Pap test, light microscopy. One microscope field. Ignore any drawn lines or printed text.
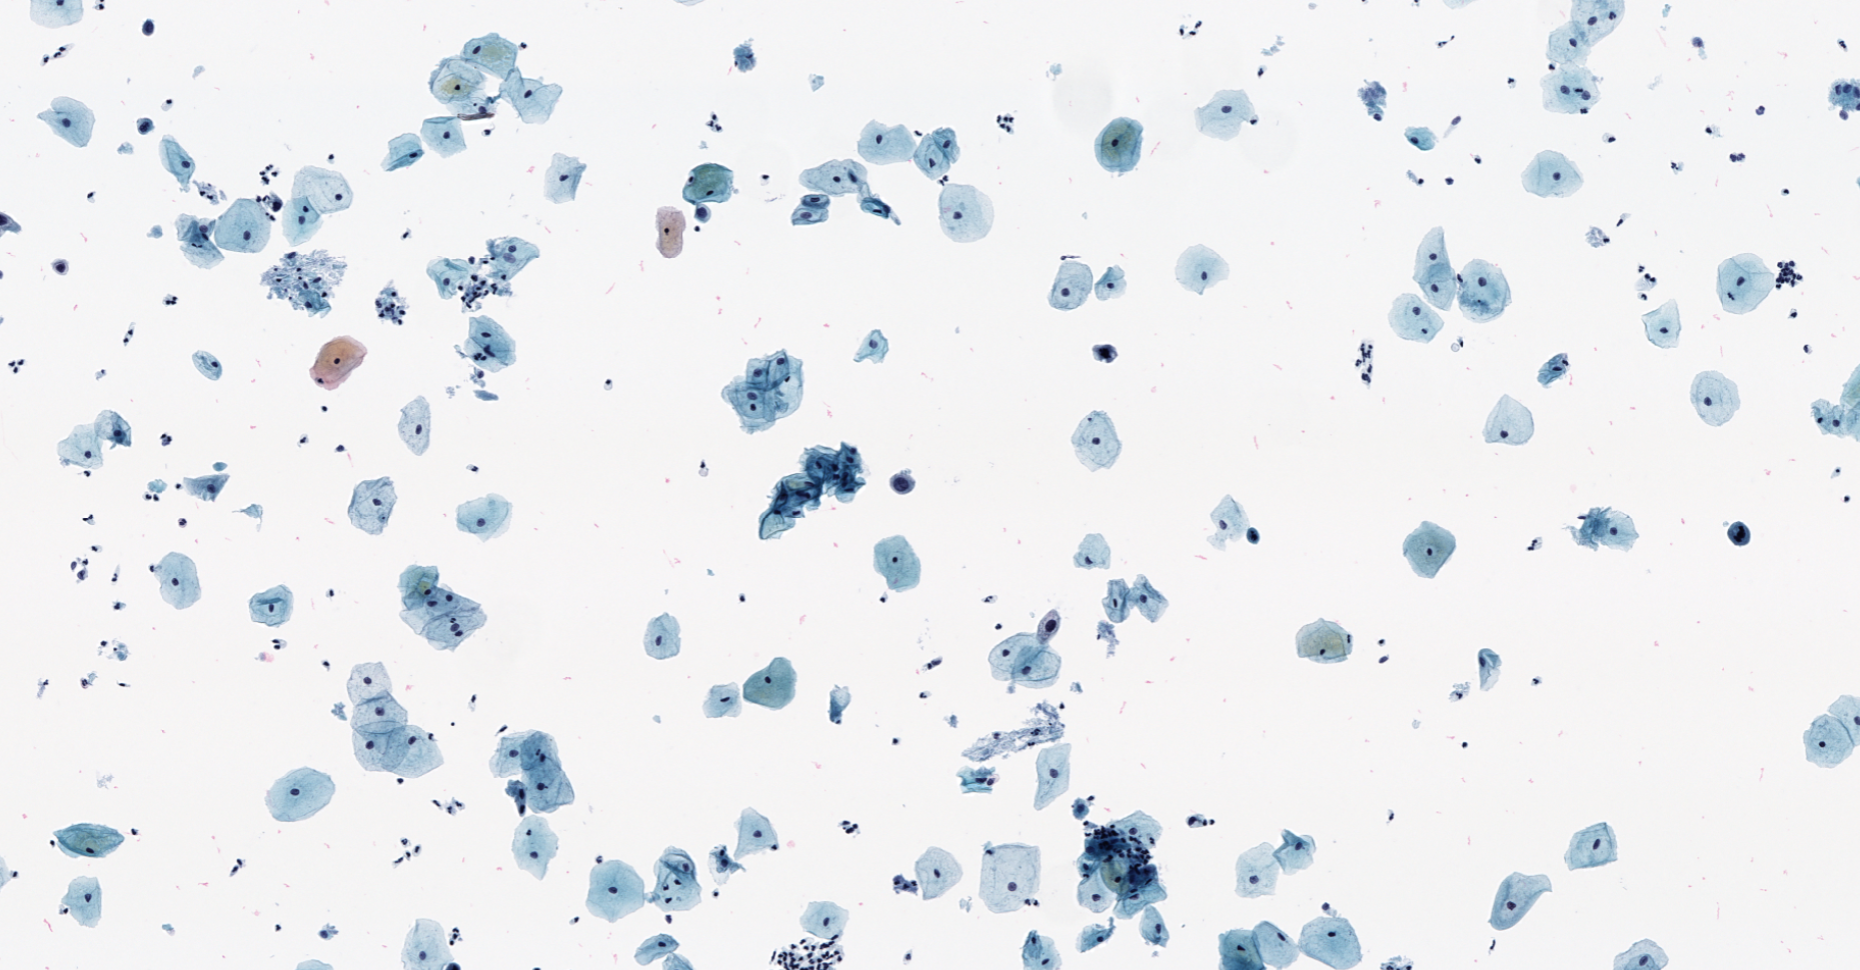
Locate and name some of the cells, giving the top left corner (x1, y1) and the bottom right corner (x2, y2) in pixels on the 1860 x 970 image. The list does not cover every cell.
1. Atypical squamous cells of undetermined significance (ASC-US): x1=677, y1=198, x2=727, y2=234
2. Atypical squamous cells of undetermined significance (ASC-US): x1=861, y1=455, x2=953, y2=532
3. Atypical squamous cells of undetermined significance (ASC-US): x1=1025, y1=603, x2=1084, y2=657
4. Pregnancy-associated change: x1=1061, y1=82, x2=1181, y2=192
5. ASC-H: x1=1089, y1=335, x2=1128, y2=375
6. Squamous metaplasia: x1=1240, y1=520, x2=1278, y2=556
7. ASC-H: x1=1714, y1=514, x2=1758, y2=556